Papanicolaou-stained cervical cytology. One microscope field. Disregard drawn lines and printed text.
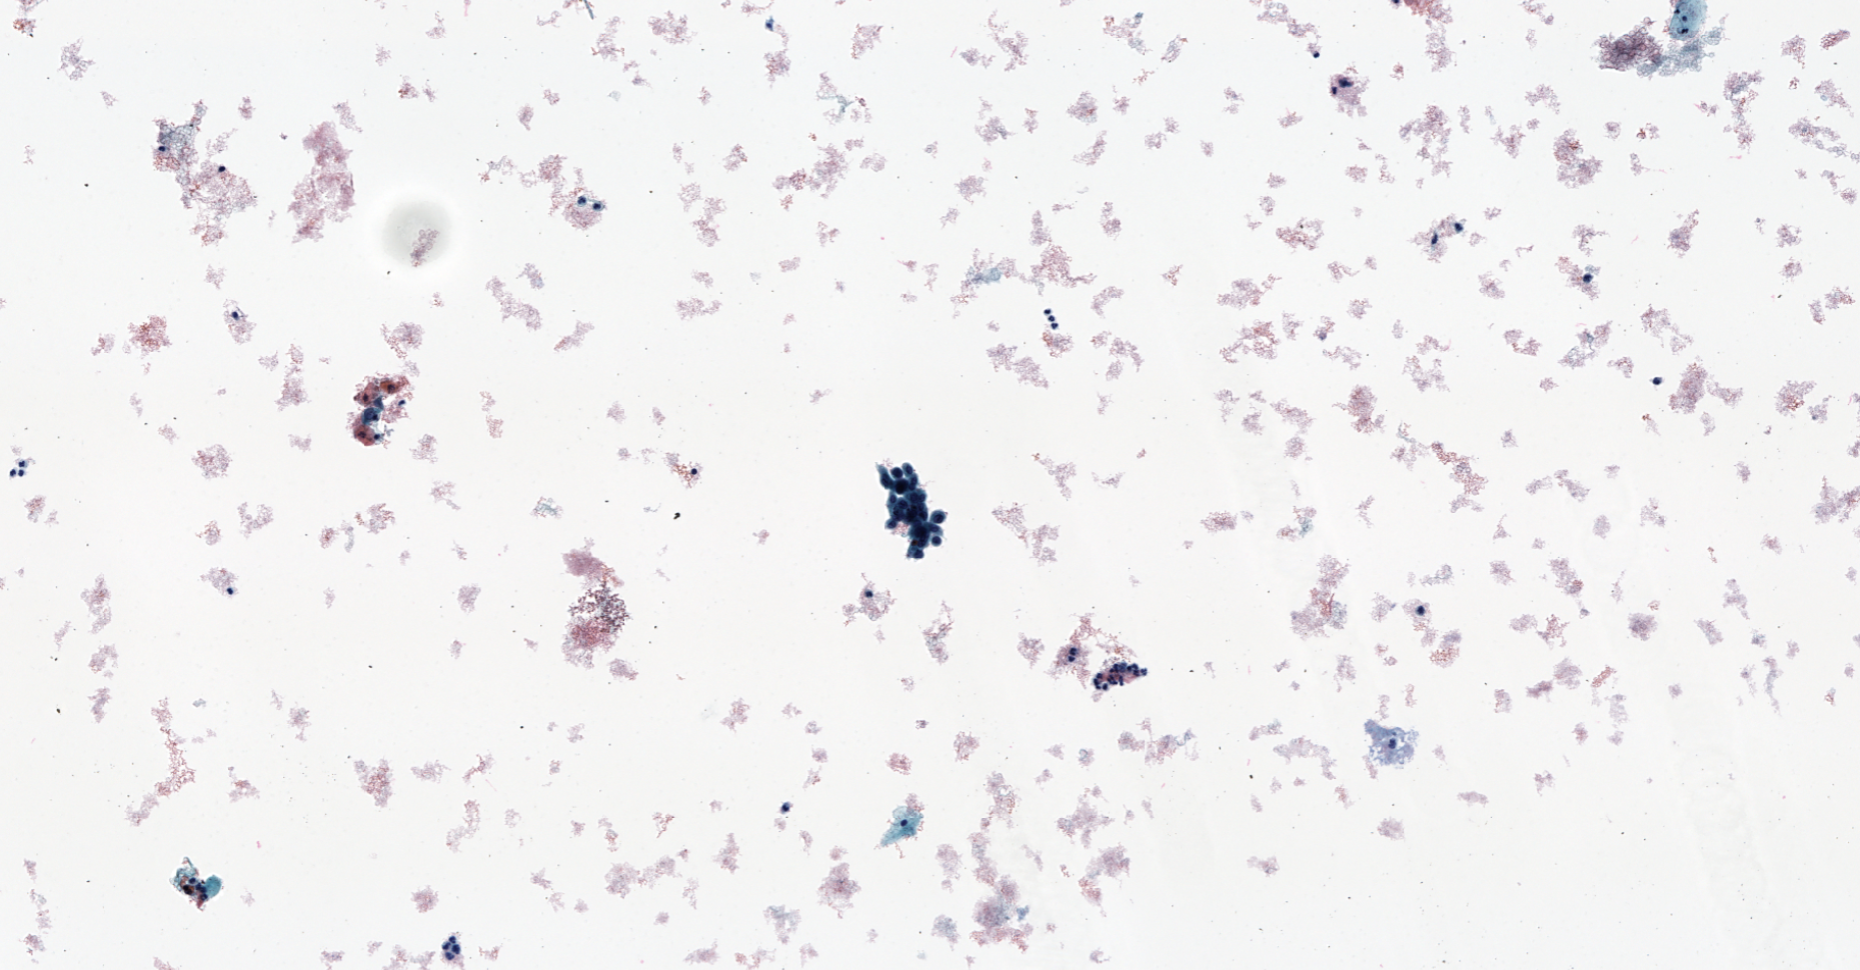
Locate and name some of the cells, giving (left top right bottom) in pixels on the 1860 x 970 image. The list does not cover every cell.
- (349 392 391 428): ASC-H